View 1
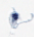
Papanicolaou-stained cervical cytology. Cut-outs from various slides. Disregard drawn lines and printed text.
Interpretation: neutrophil(s).
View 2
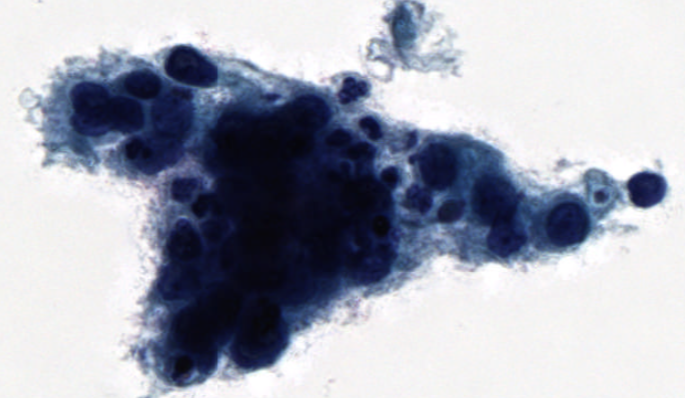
Read as ASC-H.
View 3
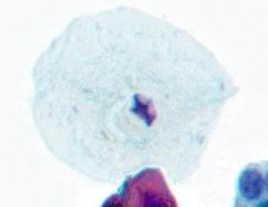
Read as superficial squamous cell(s).